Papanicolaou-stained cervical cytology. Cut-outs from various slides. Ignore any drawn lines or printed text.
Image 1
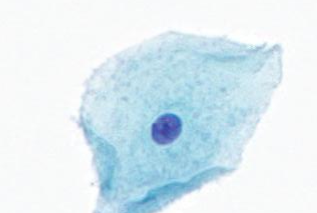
Interpretation: intermediate squamous cell(s).
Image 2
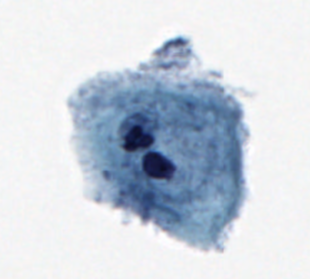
Read as Gardnerella vaginalis.
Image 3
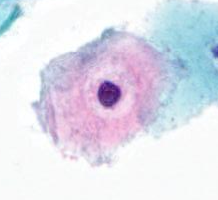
Squamous cell(s) with a perinuclear halo.